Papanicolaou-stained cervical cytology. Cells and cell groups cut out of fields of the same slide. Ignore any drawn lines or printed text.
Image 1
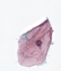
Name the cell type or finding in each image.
Read as superficial squamous cell(s).
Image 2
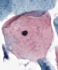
Read as superficial squamous cell(s).